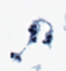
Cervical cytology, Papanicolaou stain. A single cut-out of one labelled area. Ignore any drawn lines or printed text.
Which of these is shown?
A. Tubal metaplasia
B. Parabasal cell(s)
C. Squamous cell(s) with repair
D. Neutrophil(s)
D. Neutrophil(s)